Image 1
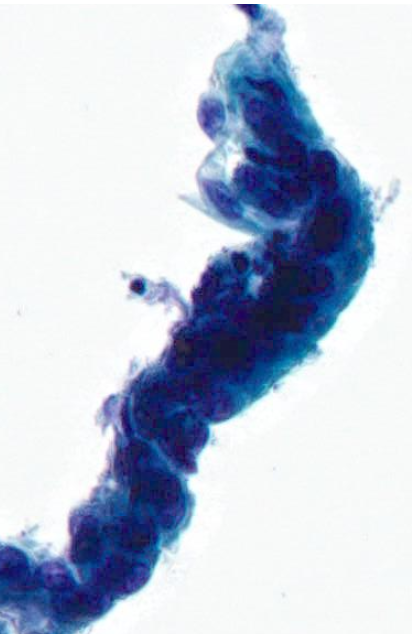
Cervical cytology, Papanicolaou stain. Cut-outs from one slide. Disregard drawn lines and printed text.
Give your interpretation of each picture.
Endocervical glandular cell(s). Category: normal cellular component.
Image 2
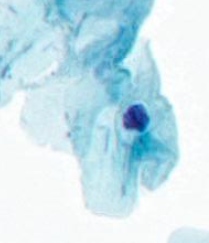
Superficial squamous cell(s).
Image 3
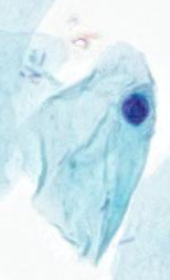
This shows superficial squamous cell(s).
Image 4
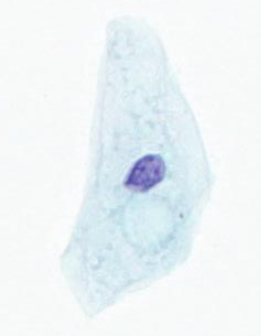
The finding here is superficial squamous cell(s).
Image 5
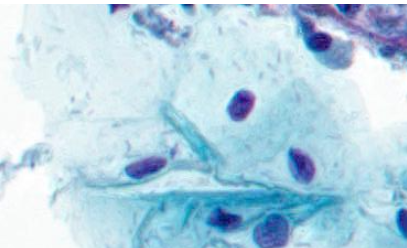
Superficial squamous cell(s).